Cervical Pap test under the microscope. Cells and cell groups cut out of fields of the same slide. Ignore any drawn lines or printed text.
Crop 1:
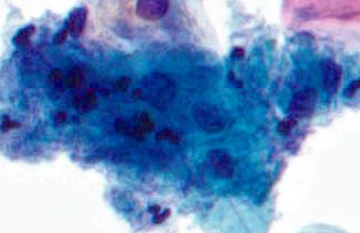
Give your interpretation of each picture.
Read as Gardnerella vaginalis (shift in flora suggestive of bacterial vaginosis).
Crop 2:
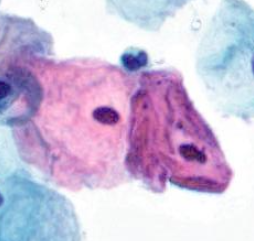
Superficial squamous cell(s).
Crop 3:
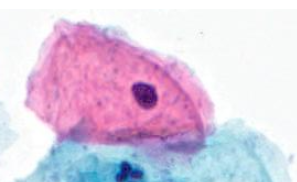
Superficial squamous cell(s). Category: normal cellular component.